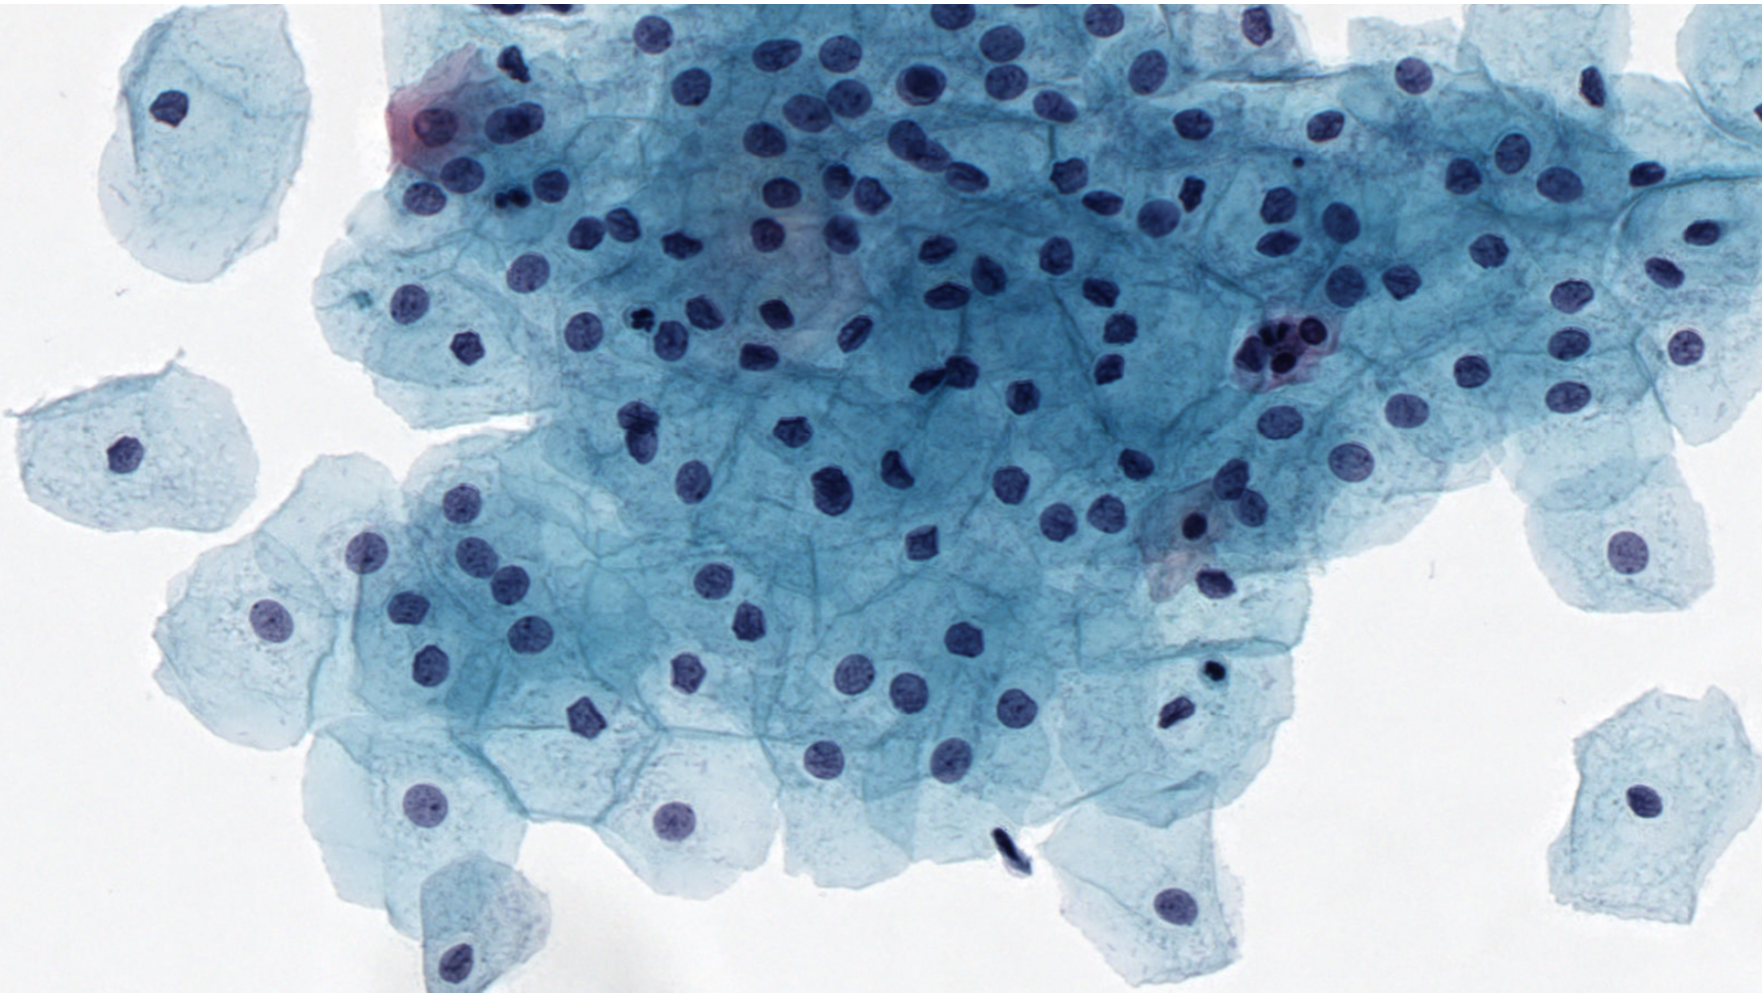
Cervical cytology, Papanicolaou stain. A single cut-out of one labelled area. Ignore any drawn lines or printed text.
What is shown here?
This shows intermediate squamous cell(s).